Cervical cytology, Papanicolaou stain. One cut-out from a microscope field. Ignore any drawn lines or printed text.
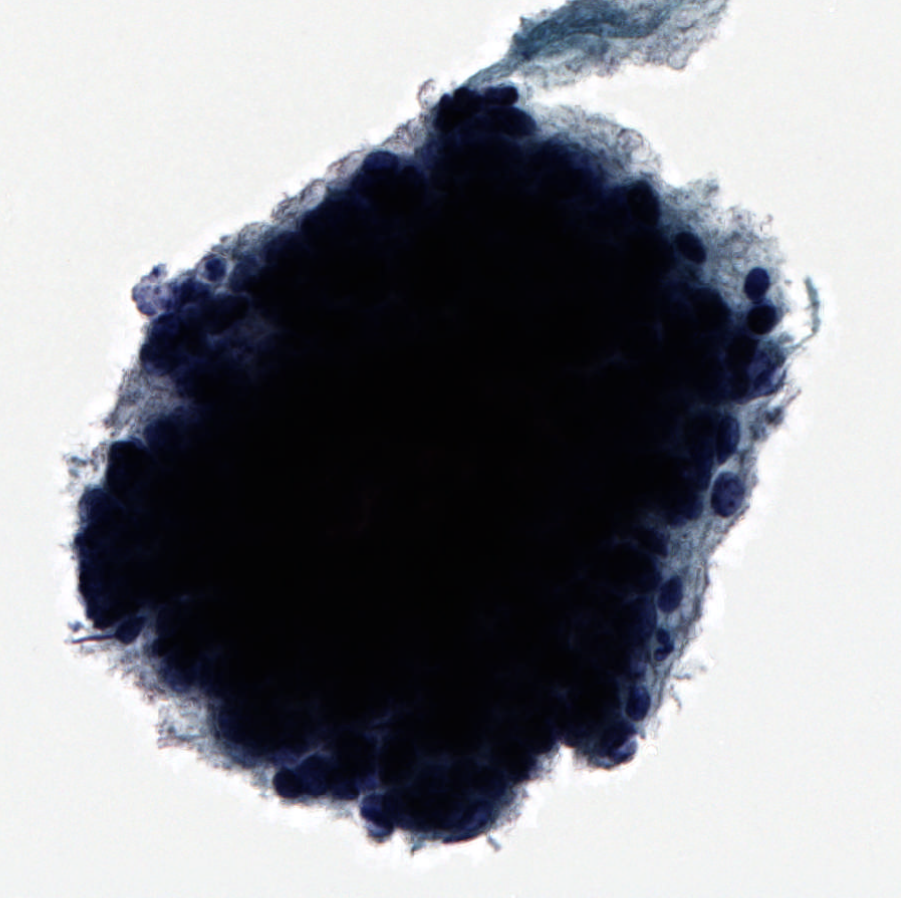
This shows high-grade squamous intraepithelial lesion (HSIL).